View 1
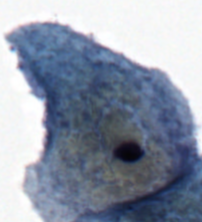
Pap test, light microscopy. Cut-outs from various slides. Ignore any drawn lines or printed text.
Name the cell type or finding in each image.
This shows superficial squamous cell(s).
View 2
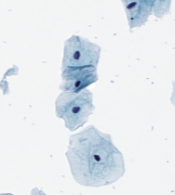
Read as superficial squamous cell(s).
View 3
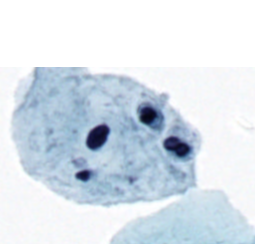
Superficial squamous cell(s).
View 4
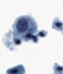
Atypical squamous cells of undetermined significance (ASC-US). Category: epithelial cell abnormality, squamous.
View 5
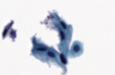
Squamous metaplasia. Category: non-neoplastic finding.